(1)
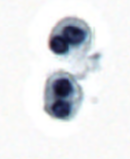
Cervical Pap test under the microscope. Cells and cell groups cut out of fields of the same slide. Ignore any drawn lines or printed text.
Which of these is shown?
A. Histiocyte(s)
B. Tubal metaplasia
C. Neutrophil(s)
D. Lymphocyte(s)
C. Neutrophil(s)
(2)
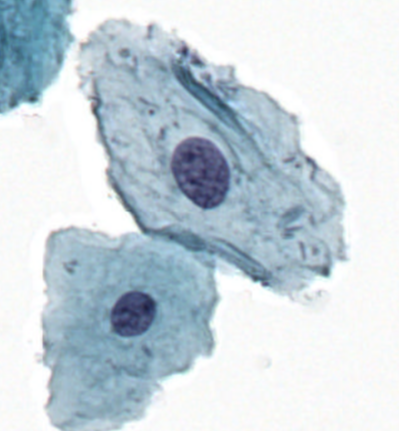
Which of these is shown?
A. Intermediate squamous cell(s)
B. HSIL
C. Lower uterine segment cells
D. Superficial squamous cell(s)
A. Intermediate squamous cell(s)
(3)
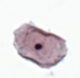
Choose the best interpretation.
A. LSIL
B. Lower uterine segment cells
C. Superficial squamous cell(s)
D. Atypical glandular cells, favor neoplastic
C. Superficial squamous cell(s)